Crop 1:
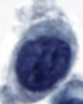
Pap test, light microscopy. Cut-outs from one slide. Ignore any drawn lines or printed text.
This shows HSIL.
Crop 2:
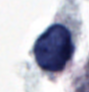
Interpretation: endometrial cells.